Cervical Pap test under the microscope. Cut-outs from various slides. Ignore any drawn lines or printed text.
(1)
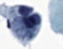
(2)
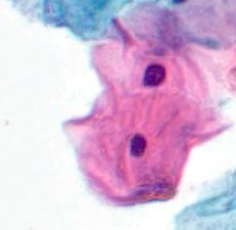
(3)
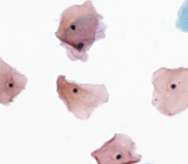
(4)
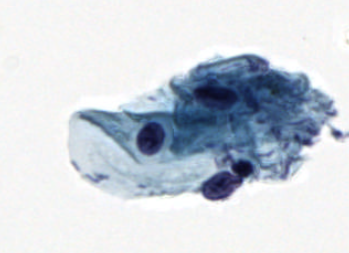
Image 1: endocervical cell(s)
Image 2: superficial squamous cell(s)
Image 3: superficial squamous cell(s)
Image 4: intermediate squamous cell(s)